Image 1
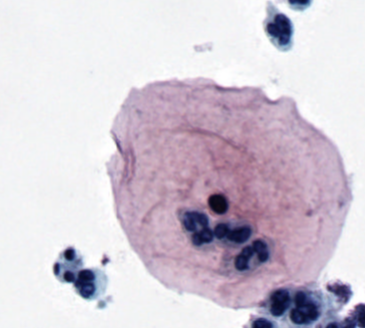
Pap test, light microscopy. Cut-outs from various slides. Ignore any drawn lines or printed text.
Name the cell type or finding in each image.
Read as superficial squamous cell(s).
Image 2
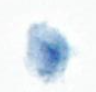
The finding here is Trichomonas vaginalis.
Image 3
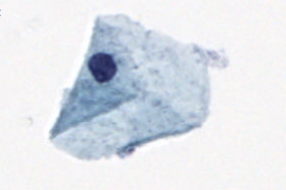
Read as intermediate squamous cell(s).
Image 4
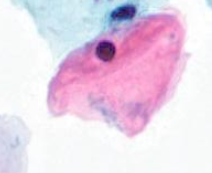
The finding here is superficial squamous cell(s).